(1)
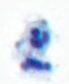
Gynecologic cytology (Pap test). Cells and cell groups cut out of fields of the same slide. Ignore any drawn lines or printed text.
This shows polymorphonuclear neutrophil(s).
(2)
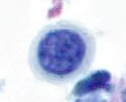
High-grade squamous intraepithelial lesion (HSIL). Category: epithelial cell abnormality, squamous.
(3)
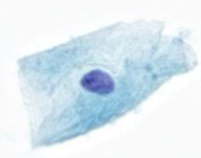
Intermediate squamous cell(s). Category: normal cellular component.
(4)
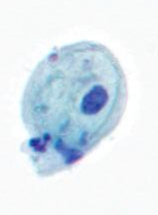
This shows intermediate squamous cell(s).
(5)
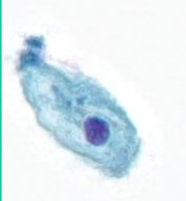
Intermediate squamous cell(s).